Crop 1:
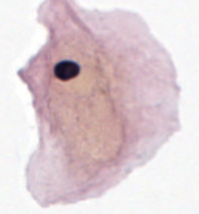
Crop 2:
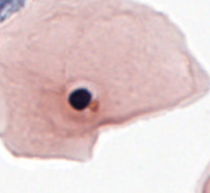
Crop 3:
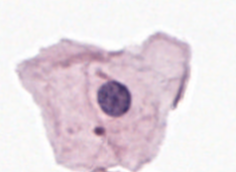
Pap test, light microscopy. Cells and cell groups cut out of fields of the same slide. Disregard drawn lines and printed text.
Crop 1: superficial squamous cell(s)
Crop 2: superficial squamous cell(s)
Crop 3: intermediate squamous cell(s)